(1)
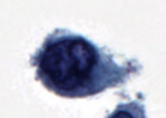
Pap test, light microscopy.
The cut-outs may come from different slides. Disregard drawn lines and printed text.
Read as atypical squamous cells, cannot exclude HSIL (ASC-H).
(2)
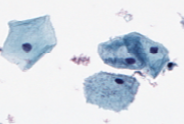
This shows intermediate squamous cell(s).
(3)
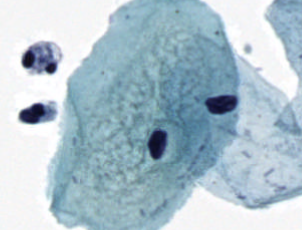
This shows superficial squamous cell(s).
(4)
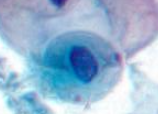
Interpretation: squamous metaplasia.